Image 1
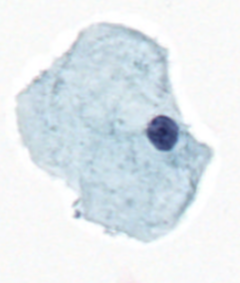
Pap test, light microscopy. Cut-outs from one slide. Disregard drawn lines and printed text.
{"finding": "intermediate squamous cell(s)", "category": "normal cellular component"}
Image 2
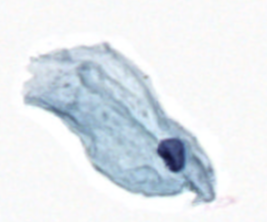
{"finding": "intermediate squamous cell(s)", "category": "normal cellular component"}
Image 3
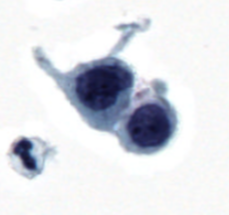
{"finding": "HSIL", "category": "epithelial cell abnormality, squamous"}
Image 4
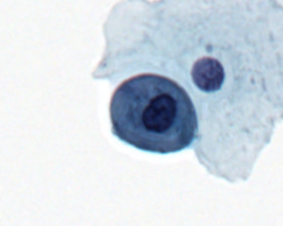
{"finding": "squamous metaplasia", "category": "non-neoplastic finding"}
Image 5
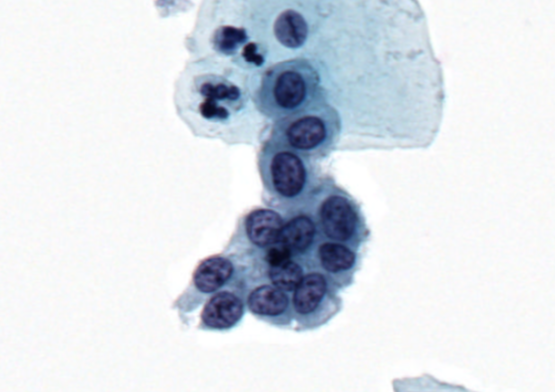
{"finding": "HSIL", "category": "epithelial cell abnormality, squamous"}